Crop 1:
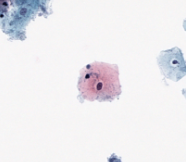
Pap test, light microscopy.
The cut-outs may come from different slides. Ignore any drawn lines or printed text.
This shows squamous cell(s) with a perinuclear halo.
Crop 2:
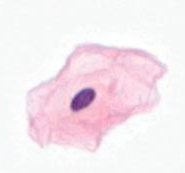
Superficial squamous cell(s). Category: normal cellular component.